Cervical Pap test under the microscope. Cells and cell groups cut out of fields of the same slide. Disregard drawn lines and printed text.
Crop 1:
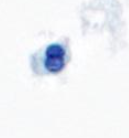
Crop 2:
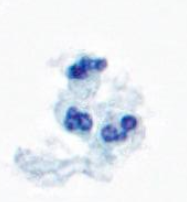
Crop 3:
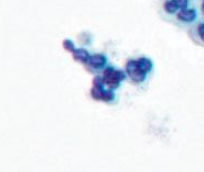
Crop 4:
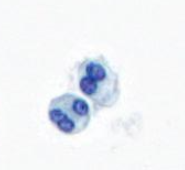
Crop 1: polymorphonuclear neutrophil(s)
Crop 2: polymorphonuclear neutrophil(s)
Crop 3: polymorphonuclear neutrophil(s)
Crop 4: polymorphonuclear neutrophil(s)